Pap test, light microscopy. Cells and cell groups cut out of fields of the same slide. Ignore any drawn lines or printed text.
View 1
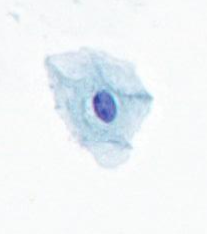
Finding: intermediate squamous cell(s)
Category: normal cellular component
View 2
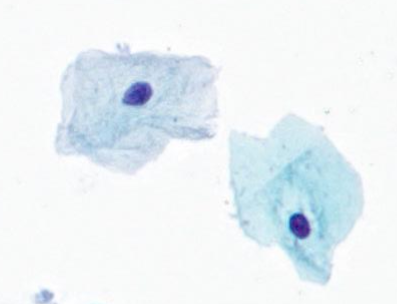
Finding: intermediate squamous cell(s)
Category: normal cellular component
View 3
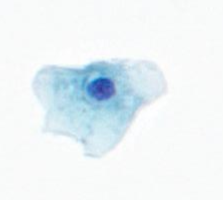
Finding: intermediate squamous cell(s)
Category: normal cellular component
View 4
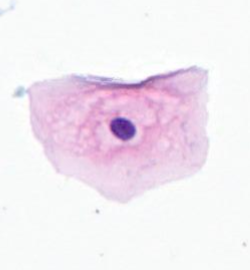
Finding: squamous cell(s) with a perinuclear halo
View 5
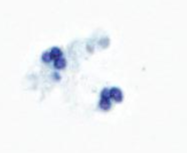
Finding: polymorphonuclear neutrophil(s)
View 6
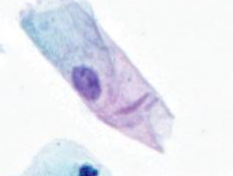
Finding: intermediate squamous cell(s)
Category: normal cellular component